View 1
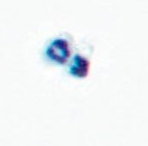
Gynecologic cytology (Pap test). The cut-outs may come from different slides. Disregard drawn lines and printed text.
Finding: polymorphonuclear neutrophil(s)
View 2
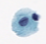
Finding: squamous metaplasia
Category: non-neoplastic finding
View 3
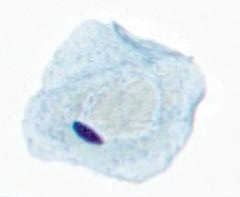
Finding: superficial squamous cell(s)
Category: normal cellular component
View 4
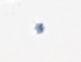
Finding: Trichomonas vaginalis
Category: organism